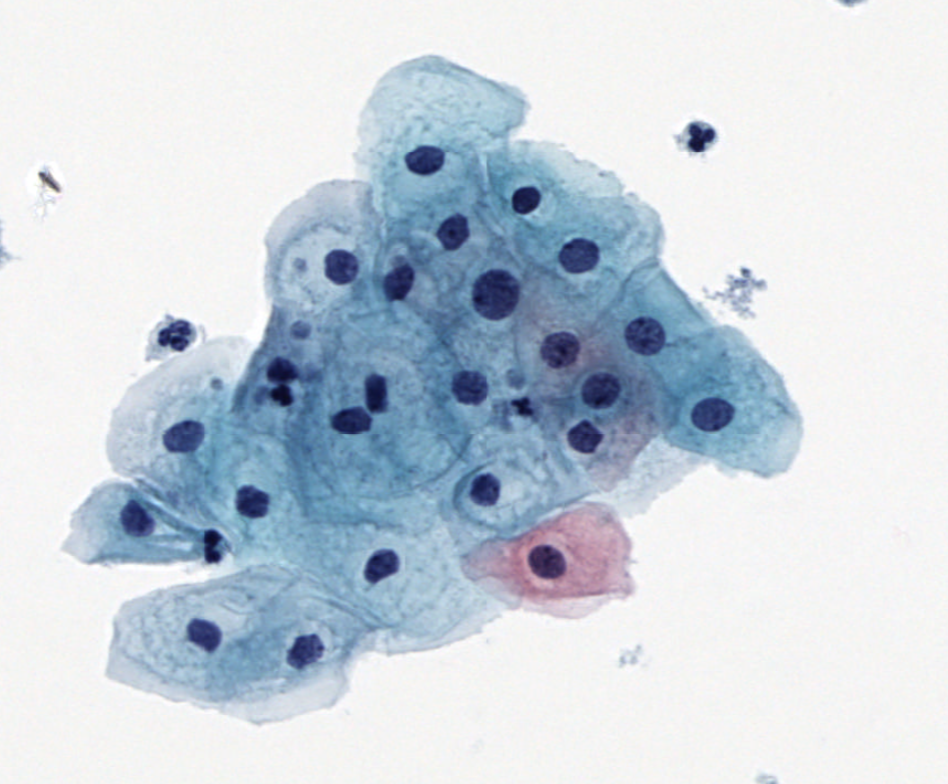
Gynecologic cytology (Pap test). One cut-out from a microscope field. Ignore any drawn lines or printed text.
Finding: intermediate squamous cell(s)
Category: normal cellular component